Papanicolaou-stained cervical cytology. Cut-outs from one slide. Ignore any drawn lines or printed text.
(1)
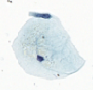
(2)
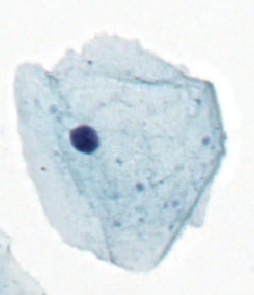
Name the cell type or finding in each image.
Image 1: superficial squamous cell(s)
Image 2: superficial squamous cell(s)